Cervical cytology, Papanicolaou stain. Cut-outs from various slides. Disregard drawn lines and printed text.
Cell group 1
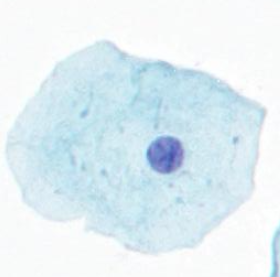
Finding: intermediate squamous cell(s)
Category: normal cellular component
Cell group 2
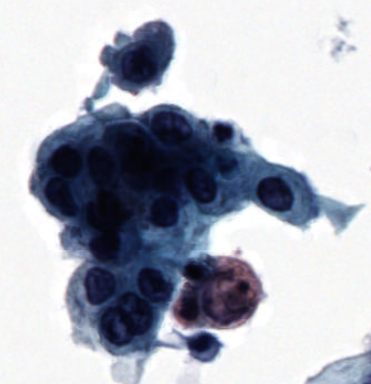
Finding: high-grade squamous intraepithelial lesion (HSIL)
Category: epithelial cell abnormality, squamous
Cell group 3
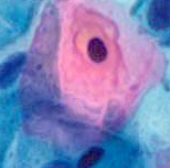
Finding: superficial squamous cell(s)
Category: normal cellular component
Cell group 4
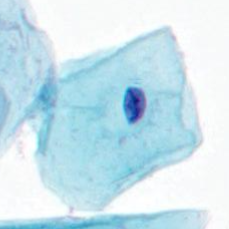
Finding: intermediate squamous cell(s)
Category: normal cellular component